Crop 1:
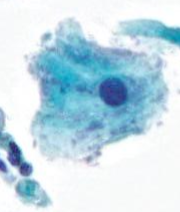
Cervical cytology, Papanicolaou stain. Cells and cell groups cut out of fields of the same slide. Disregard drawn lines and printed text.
{"finding": "Gardnerella vaginalis", "category": "organism"}
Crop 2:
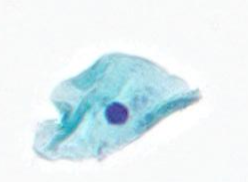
{"finding": "intermediate squamous cell(s)", "category": "normal cellular component"}
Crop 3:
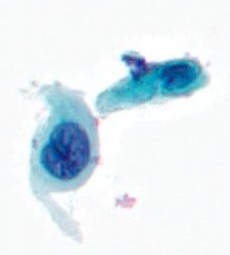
{"finding": "HSIL", "category": "epithelial cell abnormality, squamous"}
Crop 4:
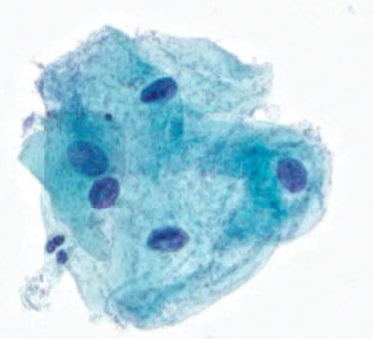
{"finding": "Gardnerella vaginalis", "category": "organism"}
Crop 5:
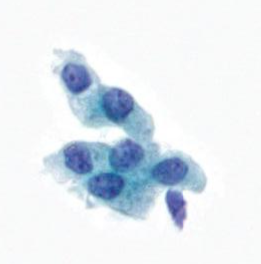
{"finding": "endocervical cell(s)", "category": "normal cellular component"}
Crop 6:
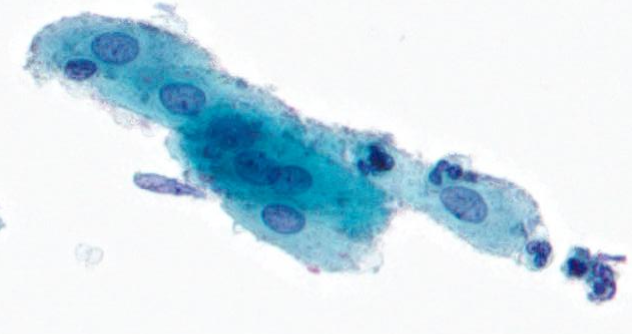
{"finding": "squamous metaplasia", "category": "non-neoplastic finding"}